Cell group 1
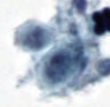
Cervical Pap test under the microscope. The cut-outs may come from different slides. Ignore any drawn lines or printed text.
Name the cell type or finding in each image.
Seen here: Trichomonas vaginalis (category: organism).
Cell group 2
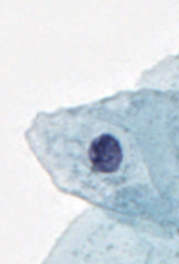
Read as intermediate squamous cell(s).
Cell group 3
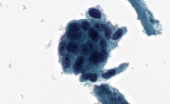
Read as HSIL.